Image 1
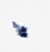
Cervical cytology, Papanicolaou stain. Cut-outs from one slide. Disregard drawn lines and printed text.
The finding here is polymorphonuclear neutrophil(s).
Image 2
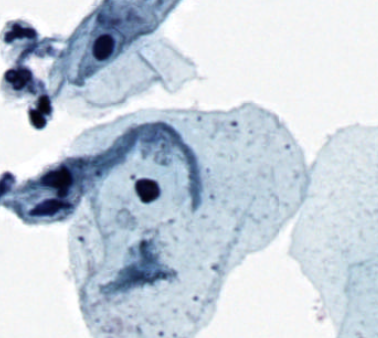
The finding here is superficial squamous cell(s).
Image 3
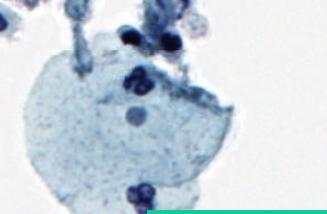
This shows intermediate squamous cell(s).
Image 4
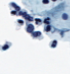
This shows polymorphonuclear neutrophil(s).
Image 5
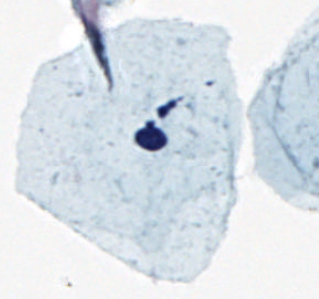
Seen here: superficial squamous cell(s) (category: normal cellular component).